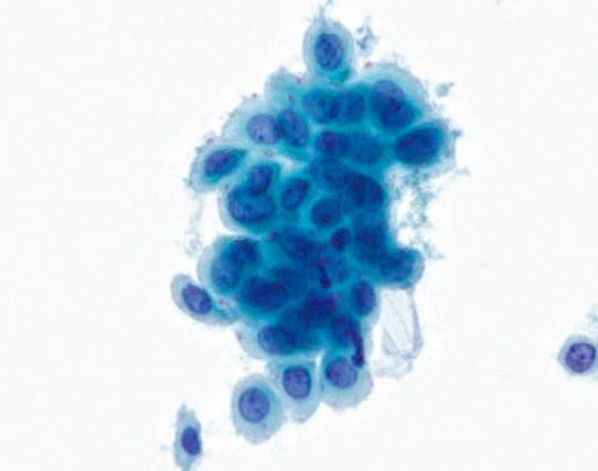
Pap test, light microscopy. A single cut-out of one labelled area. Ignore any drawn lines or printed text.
This shows basal cell(s).